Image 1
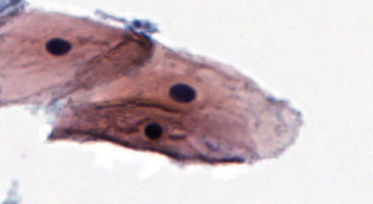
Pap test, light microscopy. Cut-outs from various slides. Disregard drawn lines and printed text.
Finding: superficial squamous cell(s)
Category: normal cellular component
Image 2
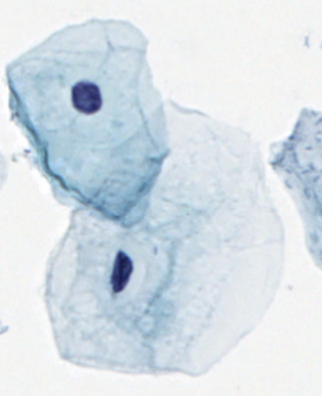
Finding: intermediate squamous cell(s)
Category: normal cellular component
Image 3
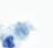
Finding: Trichomonas vaginalis
Category: organism